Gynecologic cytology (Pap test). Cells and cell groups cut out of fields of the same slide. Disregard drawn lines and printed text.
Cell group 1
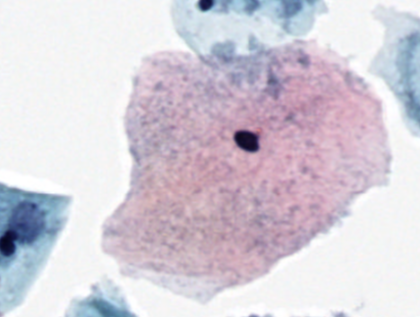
Read as shift in flora suggestive of bacterial vaginosis.
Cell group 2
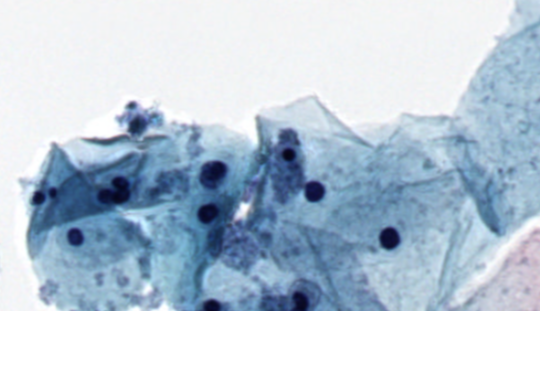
Shift in flora suggestive of bacterial vaginosis. Category: organism.
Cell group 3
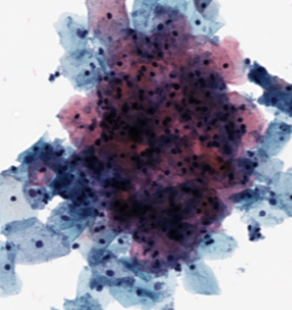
Seen here: shift in flora suggestive of bacterial vaginosis (category: organism).